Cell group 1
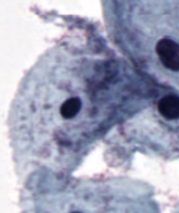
Gynecologic cytology (Pap test).
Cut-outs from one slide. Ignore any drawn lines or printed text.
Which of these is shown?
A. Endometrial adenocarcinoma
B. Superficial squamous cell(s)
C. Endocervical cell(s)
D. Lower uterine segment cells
B. Superficial squamous cell(s)
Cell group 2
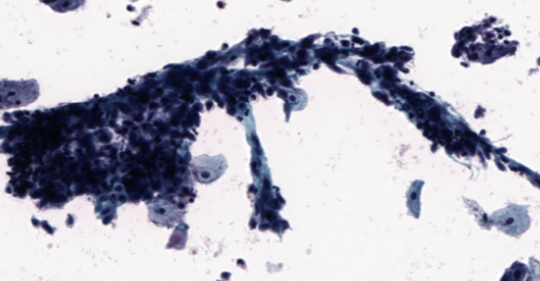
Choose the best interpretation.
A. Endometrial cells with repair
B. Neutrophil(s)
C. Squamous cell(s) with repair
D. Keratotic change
C. Squamous cell(s) with repair
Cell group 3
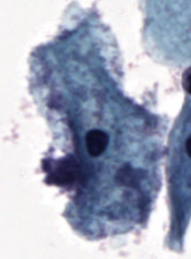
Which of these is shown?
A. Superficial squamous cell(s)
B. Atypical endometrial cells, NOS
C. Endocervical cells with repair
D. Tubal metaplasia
A. Superficial squamous cell(s)